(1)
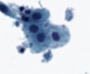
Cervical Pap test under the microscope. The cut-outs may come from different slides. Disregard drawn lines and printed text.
This shows squamous metaplasia.
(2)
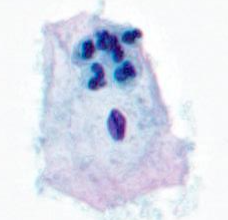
Interpretation: superficial squamous cell(s).
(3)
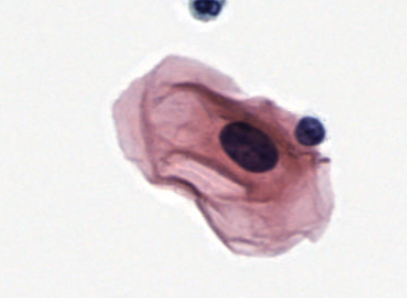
The finding here is ASC-US.
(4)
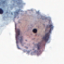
Read as superficial squamous cell(s).